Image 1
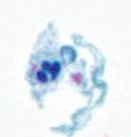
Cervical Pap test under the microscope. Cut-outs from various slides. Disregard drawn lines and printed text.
Interpretation: polymorphonuclear neutrophil(s).
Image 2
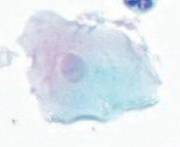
Superficial squamous cell(s).
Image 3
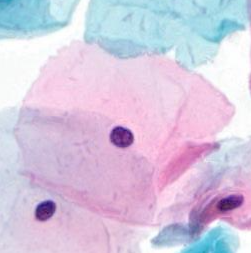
Superficial squamous cell(s).
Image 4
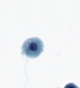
Squamous metaplasia. Category: non-neoplastic finding.
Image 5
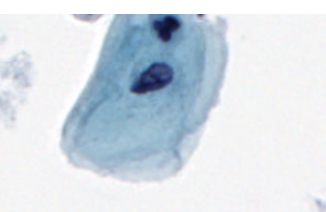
Seen here: intermediate squamous cell(s) (category: normal cellular component).
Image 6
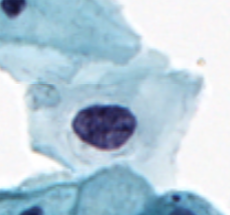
Atypical squamous cells of undetermined significance (ASC-US).